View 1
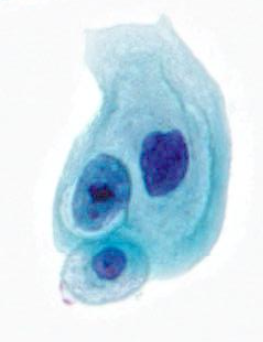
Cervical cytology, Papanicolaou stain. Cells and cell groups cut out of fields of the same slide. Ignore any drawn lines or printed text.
This shows LSIL.
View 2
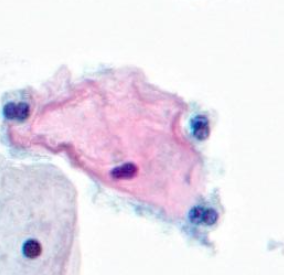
Read as superficial squamous cell(s).